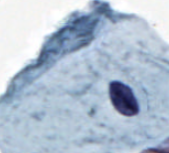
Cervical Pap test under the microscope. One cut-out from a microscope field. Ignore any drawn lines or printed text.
Read as intermediate squamous cell(s).